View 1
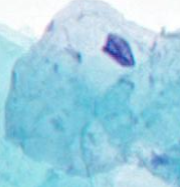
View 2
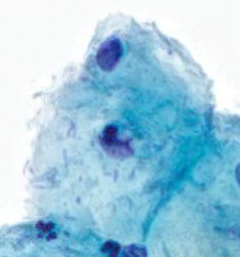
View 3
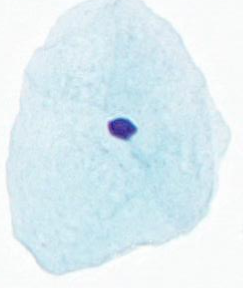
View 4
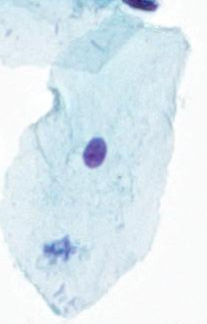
Cervical Pap test under the microscope.
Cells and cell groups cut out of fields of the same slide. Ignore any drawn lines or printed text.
View 1: intermediate squamous cell(s)
View 2: intermediate squamous cell(s)
View 3: superficial squamous cell(s)
View 4: intermediate squamous cell(s)